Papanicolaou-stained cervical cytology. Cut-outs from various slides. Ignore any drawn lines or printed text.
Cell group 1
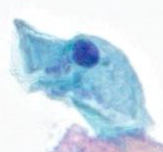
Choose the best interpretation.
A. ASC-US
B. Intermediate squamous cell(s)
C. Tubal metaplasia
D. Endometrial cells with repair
B. Intermediate squamous cell(s)
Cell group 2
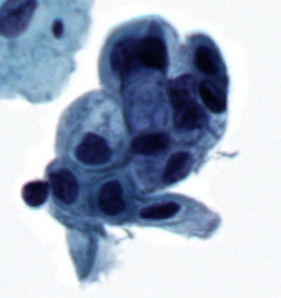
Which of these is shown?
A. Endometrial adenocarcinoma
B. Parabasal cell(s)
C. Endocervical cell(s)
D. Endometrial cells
B. Parabasal cell(s)
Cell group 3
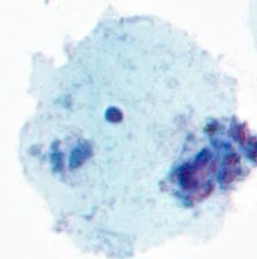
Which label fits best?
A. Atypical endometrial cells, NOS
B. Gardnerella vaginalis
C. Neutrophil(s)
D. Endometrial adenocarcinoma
B. Gardnerella vaginalis